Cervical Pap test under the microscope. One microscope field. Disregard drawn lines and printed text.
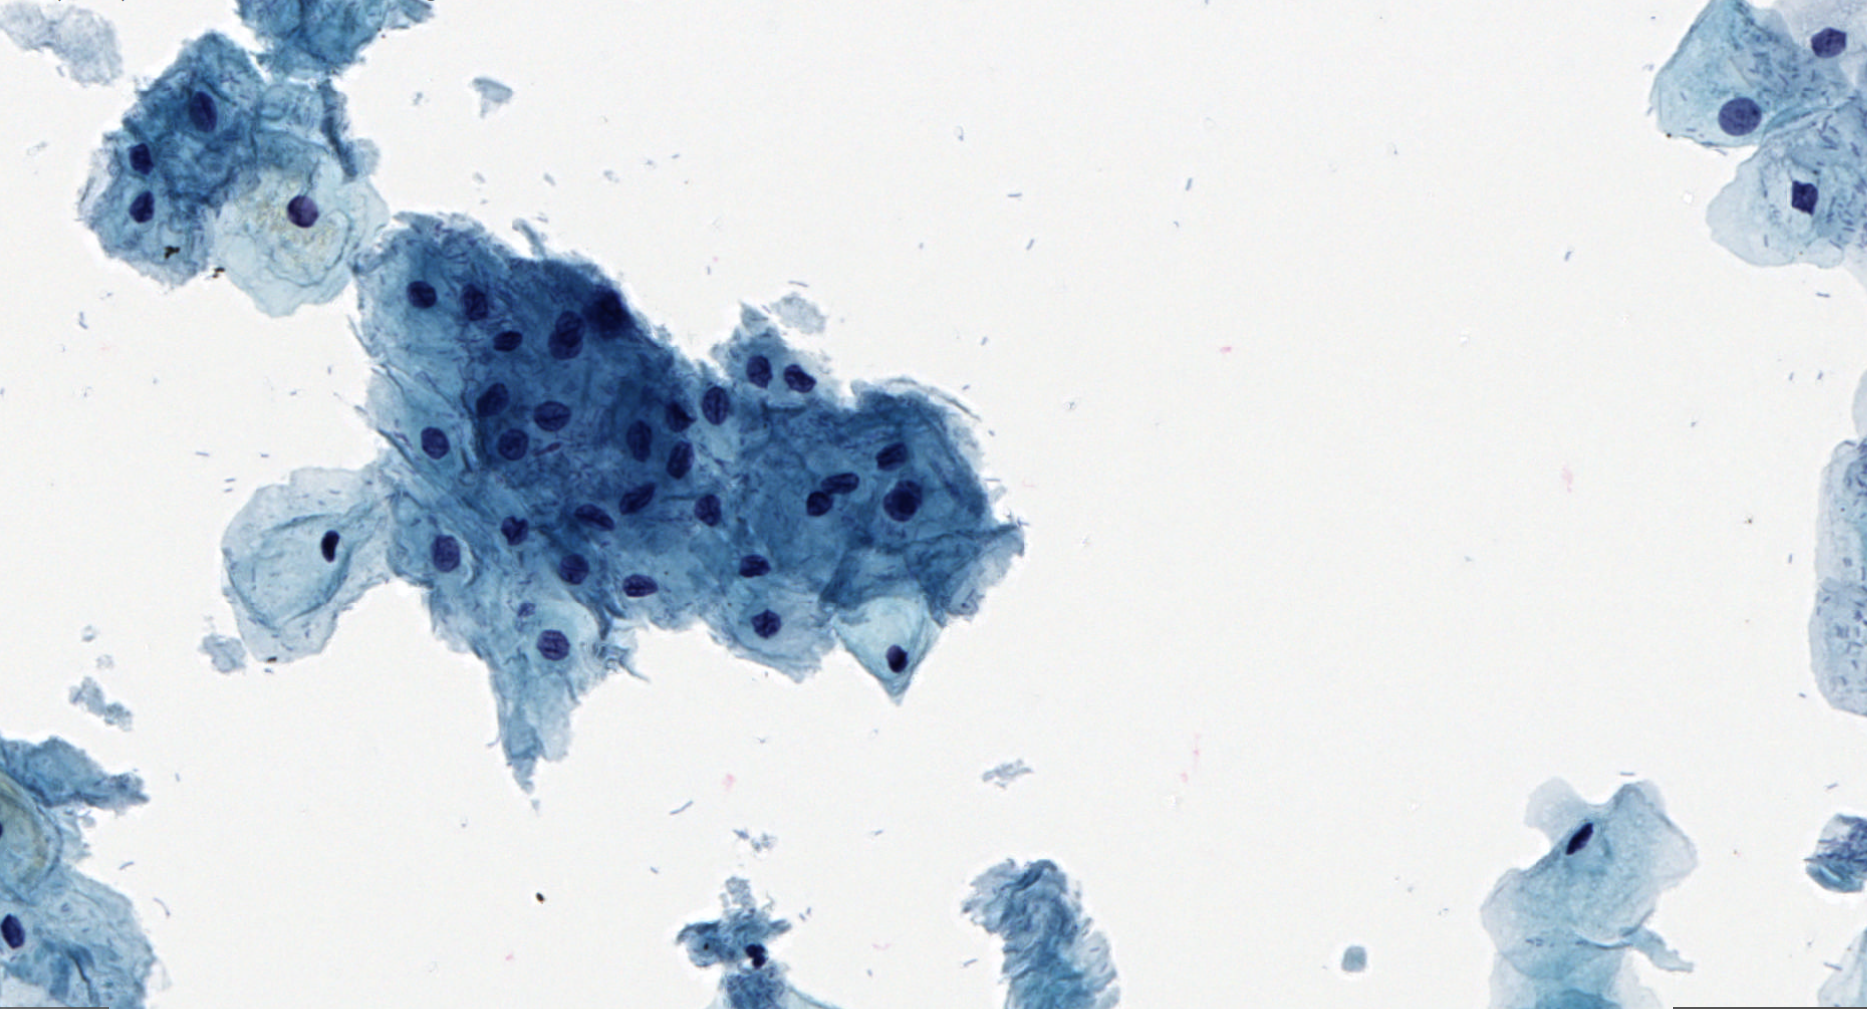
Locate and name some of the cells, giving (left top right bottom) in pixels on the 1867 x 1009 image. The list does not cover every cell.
- (205 429 426 733): superficial squamous cell(s)
- (1467 707 1710 975): superficial squamous cell(s)